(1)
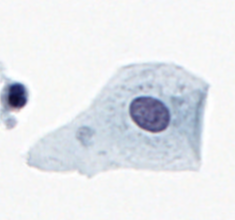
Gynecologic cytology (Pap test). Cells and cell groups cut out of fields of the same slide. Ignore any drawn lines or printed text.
Intermediate squamous cell(s). Category: normal cellular component.
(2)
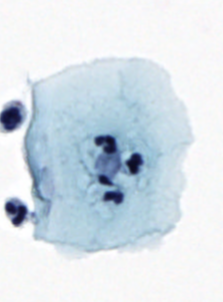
Seen here: intermediate squamous cell(s) (category: normal cellular component).
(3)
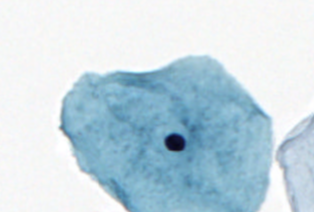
Read as superficial squamous cell(s).
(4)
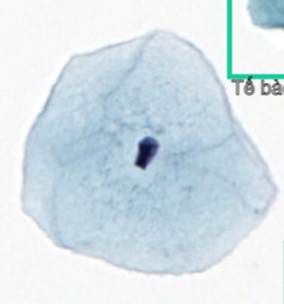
Superficial squamous cell(s).
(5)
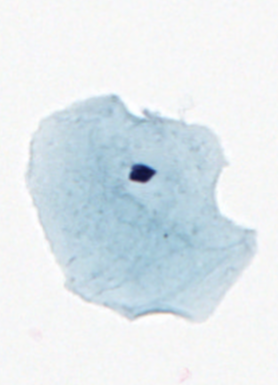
This shows superficial squamous cell(s).
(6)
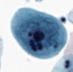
Seen here: parabasal cell(s) (category: normal cellular component).
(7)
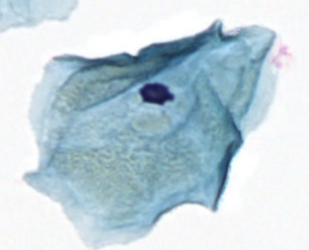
Intermediate squamous cell(s). Category: normal cellular component.
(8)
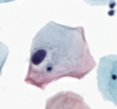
ASC-US. Category: epithelial cell abnormality, squamous.